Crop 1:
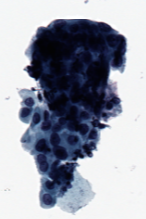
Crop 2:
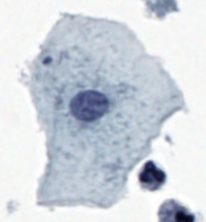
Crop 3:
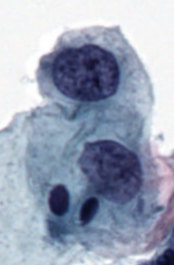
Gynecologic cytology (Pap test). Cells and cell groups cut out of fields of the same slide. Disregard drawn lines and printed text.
Crop 1: endocervical cell(s)
Crop 2: intermediate squamous cell(s)
Crop 3: high-grade squamous intraepithelial lesion (HSIL)